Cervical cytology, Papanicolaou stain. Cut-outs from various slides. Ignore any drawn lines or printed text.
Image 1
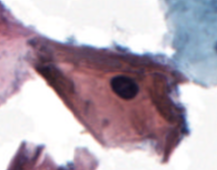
Read as superficial squamous cell(s).
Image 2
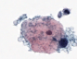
Read as superficial squamous cell(s).